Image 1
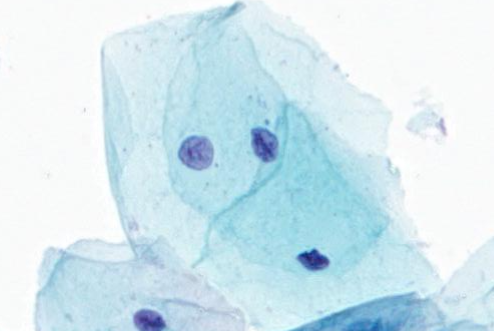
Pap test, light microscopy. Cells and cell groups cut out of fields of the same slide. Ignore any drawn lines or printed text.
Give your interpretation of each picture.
Intermediate squamous cell(s). Category: normal cellular component.
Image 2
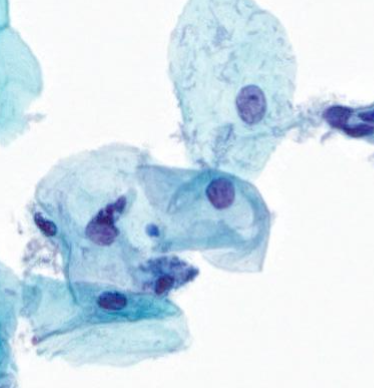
Intermediate squamous cell(s). Category: normal cellular component.
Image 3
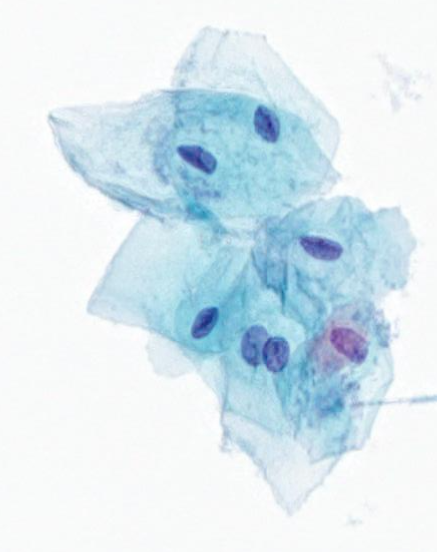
Seen here: intermediate squamous cell(s) (category: normal cellular component).
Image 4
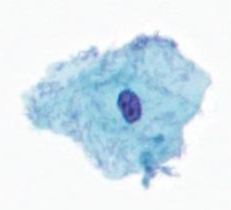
The finding here is intermediate squamous cell(s).